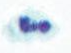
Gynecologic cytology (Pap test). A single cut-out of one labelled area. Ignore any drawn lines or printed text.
Finding: neutrophil(s)